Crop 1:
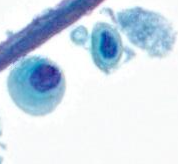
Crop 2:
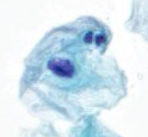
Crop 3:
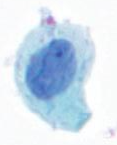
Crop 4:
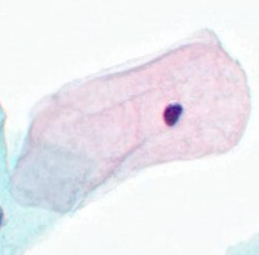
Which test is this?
Cervical cytology, Papanicolaou stain.
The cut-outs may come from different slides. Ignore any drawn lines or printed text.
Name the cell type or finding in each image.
Crop 1: parabasal cell(s)
Crop 2: intermediate squamous cell(s)
Crop 3: HSIL
Crop 4: superficial squamous cell(s)